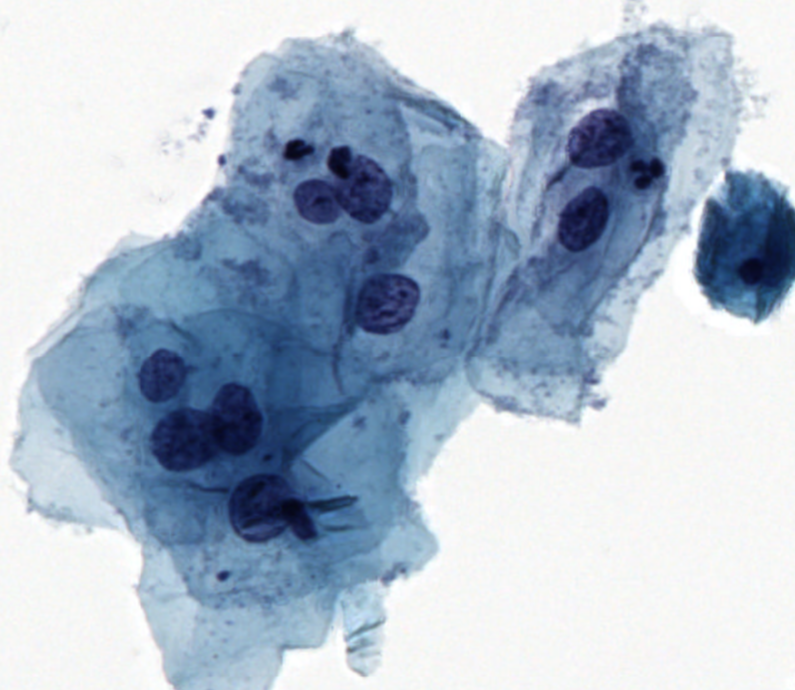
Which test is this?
Papanicolaou-stained cervical cytology.
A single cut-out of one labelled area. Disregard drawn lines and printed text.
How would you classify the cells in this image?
Intermediate squamous cell(s). Category: normal cellular component.